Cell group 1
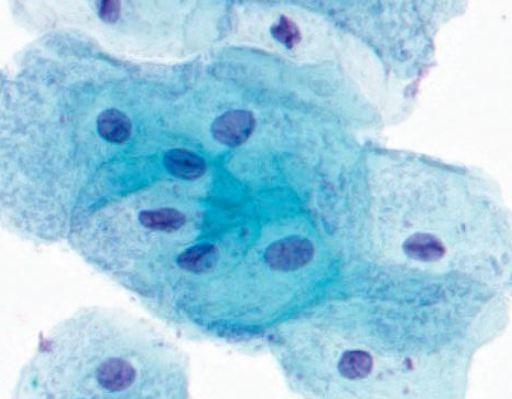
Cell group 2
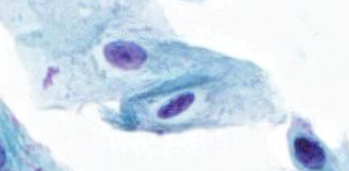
Cervical Pap test under the microscope.
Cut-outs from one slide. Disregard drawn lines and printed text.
Cell group 1: shift in flora suggestive of bacterial vaginosis
Cell group 2: superficial squamous cell(s)